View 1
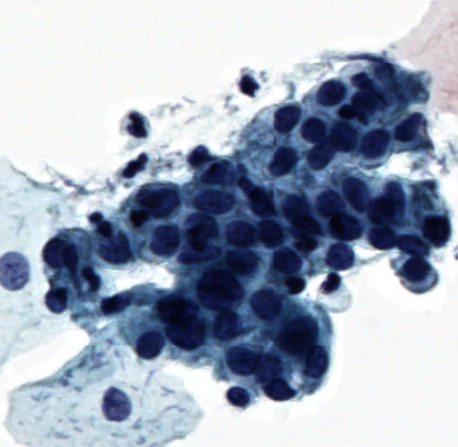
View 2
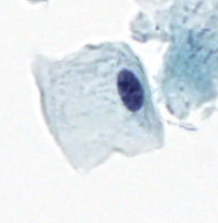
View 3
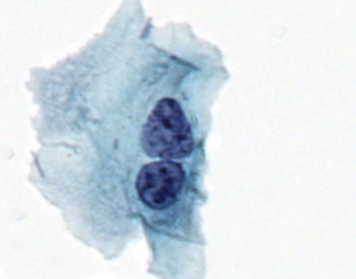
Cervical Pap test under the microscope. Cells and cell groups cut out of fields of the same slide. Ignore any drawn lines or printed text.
View 1: endocervical glandular cell(s)
View 2: intermediate squamous cell(s)
View 3: low-grade squamous intraepithelial lesion (LSIL)